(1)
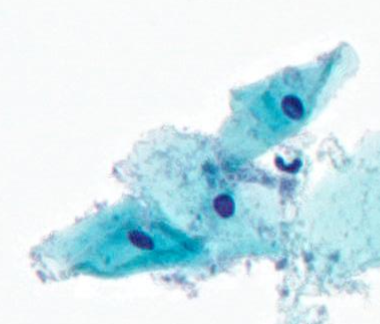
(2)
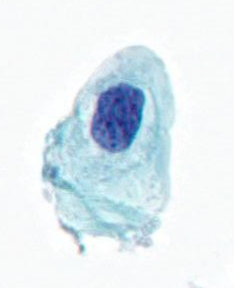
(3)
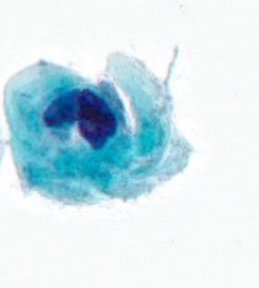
Cervical cytology, Papanicolaou stain.
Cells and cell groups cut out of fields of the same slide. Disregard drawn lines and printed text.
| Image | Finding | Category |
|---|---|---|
| 1 | intermediate squamous cell(s) | normal cellular component |
| 2 | LSIL | epithelial cell abnormality, squamous |
| 3 | LSIL | epithelial cell abnormality, squamous |